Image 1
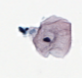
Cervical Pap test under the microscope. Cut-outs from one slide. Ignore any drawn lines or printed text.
Superficial squamous cell(s).
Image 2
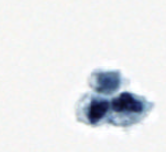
The finding here is neutrophil(s).
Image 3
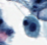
Squamous metaplasia. Category: non-neoplastic finding.
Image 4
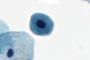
Squamous metaplasia. Category: non-neoplastic finding.
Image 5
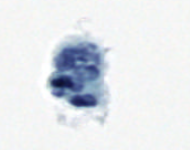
Interpretation: neutrophil(s).